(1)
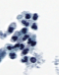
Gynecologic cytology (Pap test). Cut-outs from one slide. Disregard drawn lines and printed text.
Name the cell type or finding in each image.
The finding here is polymorphonuclear neutrophil(s).
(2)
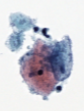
Seen here: Gardnerella vaginalis (category: organism).
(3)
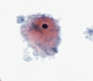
Read as Gardnerella vaginalis.
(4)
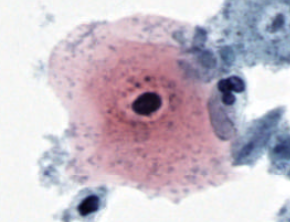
This shows Gardnerella vaginalis.
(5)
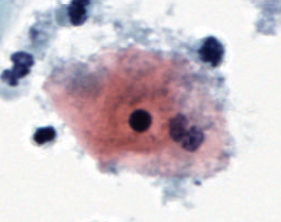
Interpretation: Gardnerella vaginalis.
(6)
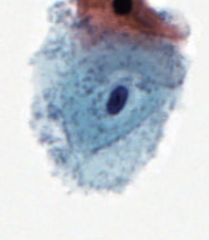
The finding here is Gardnerella vaginalis.